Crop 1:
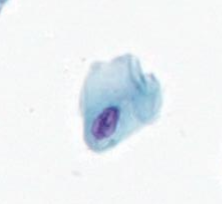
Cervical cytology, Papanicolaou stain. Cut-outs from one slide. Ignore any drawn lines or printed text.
{"finding": "intermediate squamous cell(s)", "category": "normal cellular component"}
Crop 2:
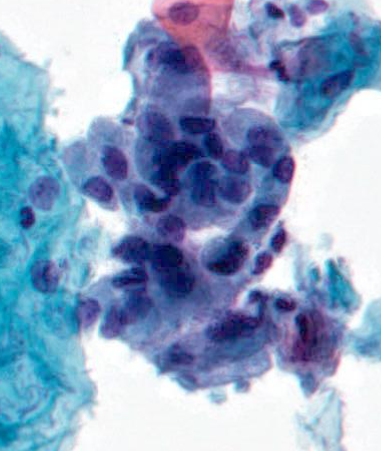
{"finding": "endocervical cell(s)", "category": "normal cellular component"}